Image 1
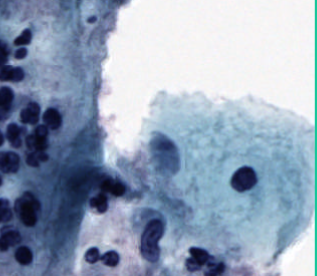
Cervical Pap test under the microscope.
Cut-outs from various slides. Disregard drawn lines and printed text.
Trichomonas vaginalis.
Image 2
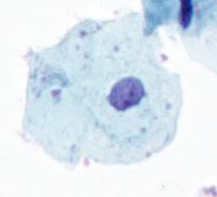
Read as intermediate squamous cell(s).
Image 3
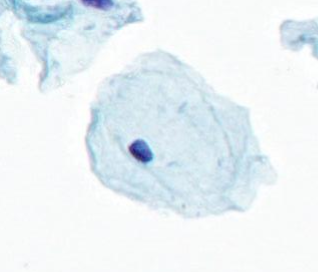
Seen here: superficial squamous cell(s) (category: normal cellular component).
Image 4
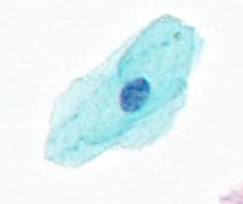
Intermediate squamous cell(s). Category: normal cellular component.